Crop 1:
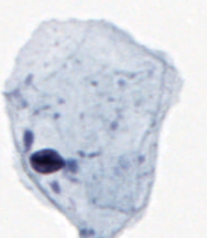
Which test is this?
Papanicolaou-stained cervical cytology.
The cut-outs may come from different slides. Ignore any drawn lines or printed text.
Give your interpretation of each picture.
The finding here is intermediate squamous cell(s).
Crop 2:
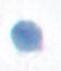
Seen here: Trichomonas vaginalis (category: organism).
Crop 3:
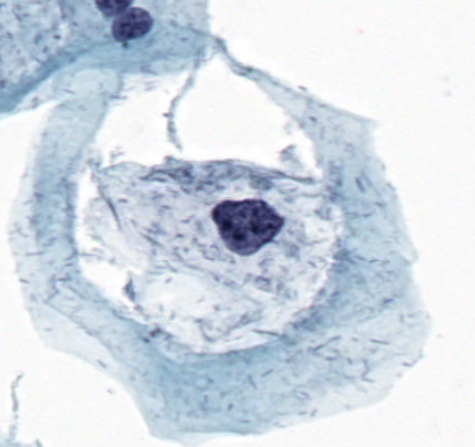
The finding here is squamous cell(s) with a perinuclear halo.
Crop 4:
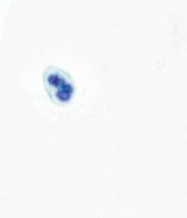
This shows neutrophil(s).
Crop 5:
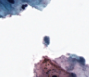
This shows Trichomonas vaginalis.
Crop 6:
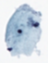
Seen here: superficial squamous cell(s) (category: normal cellular component).
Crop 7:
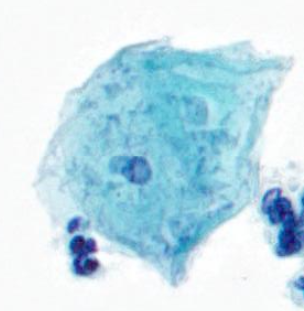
Superficial squamous cell(s).
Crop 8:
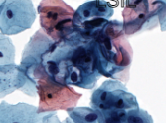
Low-grade squamous intraepithelial lesion (LSIL). Category: epithelial cell abnormality, squamous.